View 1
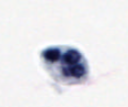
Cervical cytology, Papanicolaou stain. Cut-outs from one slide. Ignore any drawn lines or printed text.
Finding: polymorphonuclear neutrophil(s)
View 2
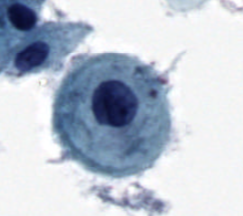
Finding: low-grade squamous intraepithelial lesion (LSIL)
Category: epithelial cell abnormality, squamous
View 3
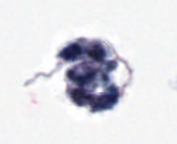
Finding: polymorphonuclear neutrophil(s)
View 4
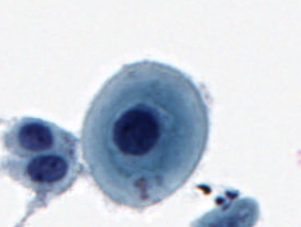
Finding: atypical squamous cells, cannot exclude HSIL (ASC-H)
Category: epithelial cell abnormality, squamous